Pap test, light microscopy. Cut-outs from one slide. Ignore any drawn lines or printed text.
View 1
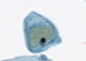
This shows pregnancy-associated change.
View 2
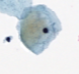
Pregnancy-associated change. Category: non-neoplastic finding.
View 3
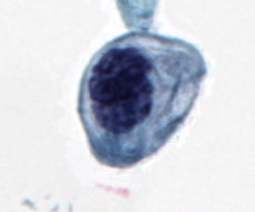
Seen here: HSIL (category: epithelial cell abnormality, squamous).
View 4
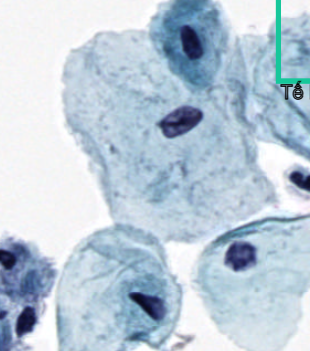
Seen here: intermediate squamous cell(s) (category: normal cellular component).
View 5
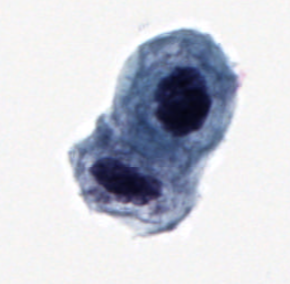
Atypical squamous cells, cannot exclude HSIL (ASC-H).
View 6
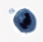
This shows atypical squamous cells, cannot exclude HSIL (ASC-H).